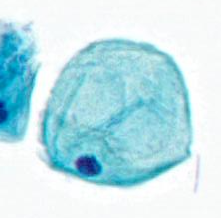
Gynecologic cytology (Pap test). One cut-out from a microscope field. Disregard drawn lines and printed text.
Finding: superficial squamous cell(s)
Category: normal cellular component